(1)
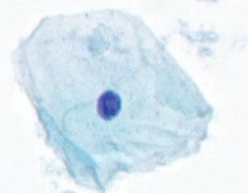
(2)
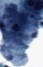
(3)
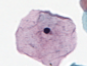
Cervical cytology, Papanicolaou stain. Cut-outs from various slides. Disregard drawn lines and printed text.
Image 1: intermediate squamous cell(s)
Image 2: Gardnerella vaginalis (shift in flora suggestive of bacterial vaginosis)
Image 3: superficial squamous cell(s)